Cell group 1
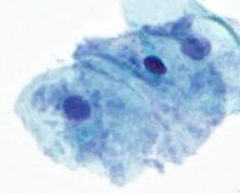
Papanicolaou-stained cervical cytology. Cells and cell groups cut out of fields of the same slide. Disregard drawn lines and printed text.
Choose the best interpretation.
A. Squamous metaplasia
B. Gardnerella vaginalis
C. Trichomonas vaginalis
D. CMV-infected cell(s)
B. Gardnerella vaginalis
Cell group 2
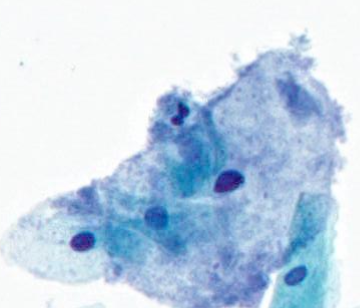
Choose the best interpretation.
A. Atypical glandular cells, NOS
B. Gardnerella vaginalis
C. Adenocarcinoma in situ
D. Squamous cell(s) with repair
B. Gardnerella vaginalis